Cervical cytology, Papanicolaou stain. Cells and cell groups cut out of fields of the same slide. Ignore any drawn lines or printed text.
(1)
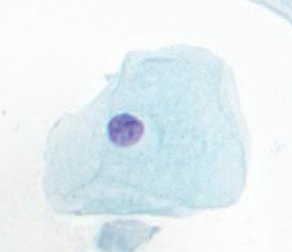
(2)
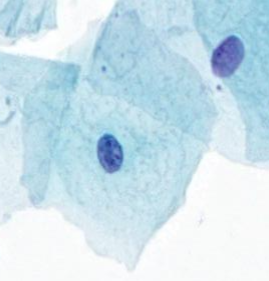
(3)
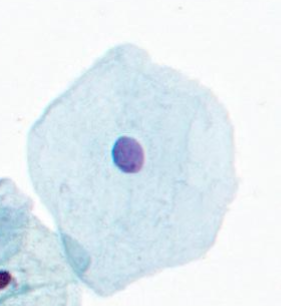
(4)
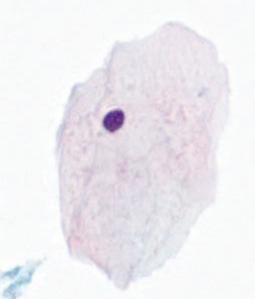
Image 1: intermediate squamous cell(s)
Image 2: intermediate squamous cell(s)
Image 3: intermediate squamous cell(s)
Image 4: superficial squamous cell(s)